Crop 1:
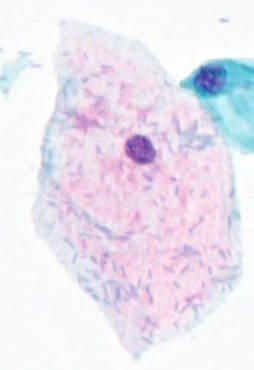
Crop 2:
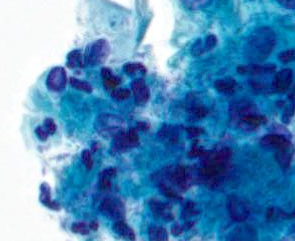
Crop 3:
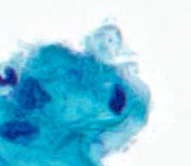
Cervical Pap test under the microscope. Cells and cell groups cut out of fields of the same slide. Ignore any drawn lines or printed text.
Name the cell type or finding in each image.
Crop 1: superficial squamous cell(s)
Crop 2: Gardnerella vaginalis
Crop 3: superficial squamous cell(s)